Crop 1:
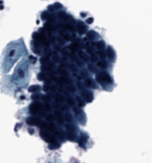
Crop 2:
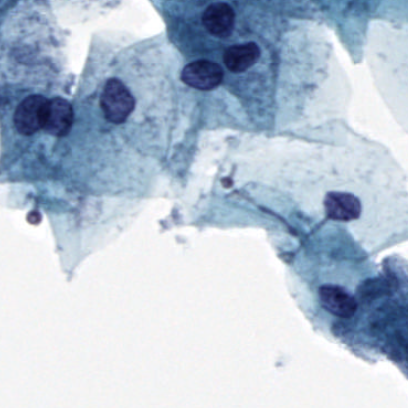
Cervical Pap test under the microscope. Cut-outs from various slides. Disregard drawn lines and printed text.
Crop 1: endocervical cell(s)
Crop 2: fungal organisms morphologically consistent with Candida spp.